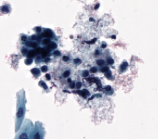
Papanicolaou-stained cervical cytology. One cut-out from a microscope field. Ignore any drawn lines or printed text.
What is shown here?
Read as squamous metaplasia.